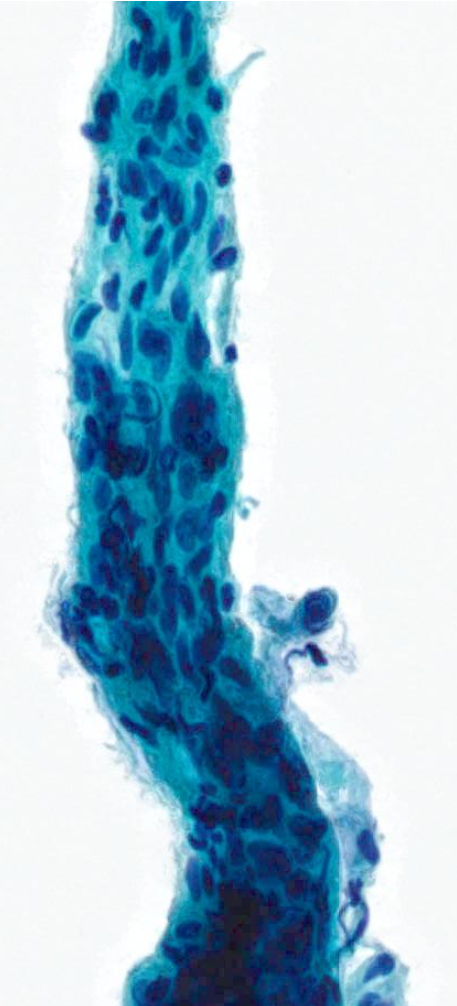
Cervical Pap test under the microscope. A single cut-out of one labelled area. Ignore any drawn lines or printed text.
Squamous metaplasia. Category: non-neoplastic finding.